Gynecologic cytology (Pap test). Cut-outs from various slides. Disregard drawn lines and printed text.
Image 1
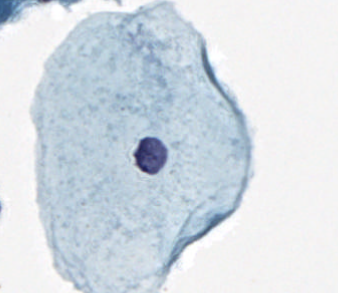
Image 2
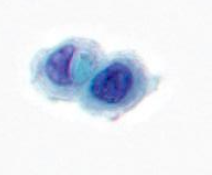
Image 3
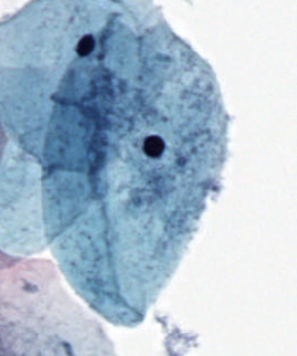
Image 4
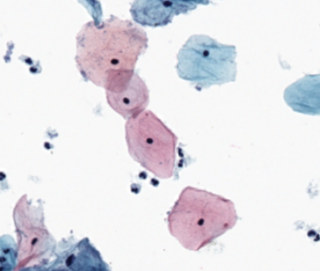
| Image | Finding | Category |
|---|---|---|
| 1 | intermediate squamous cell(s) | normal cellular component |
| 2 | HSIL | epithelial cell abnormality, squamous |
| 3 | Gardnerella vaginalis | organism |
| 4 | superficial squamous cell(s) | normal cellular component |